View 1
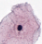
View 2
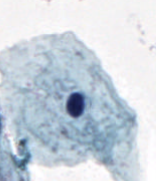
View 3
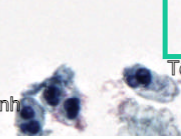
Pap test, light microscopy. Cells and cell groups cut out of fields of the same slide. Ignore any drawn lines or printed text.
View 1: superficial squamous cell(s)
View 2: intermediate squamous cell(s)
View 3: polymorphonuclear neutrophil(s)